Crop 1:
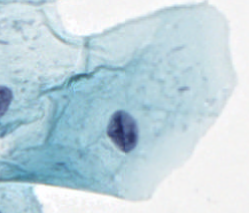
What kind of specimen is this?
Cervical cytology, Papanicolaou stain.
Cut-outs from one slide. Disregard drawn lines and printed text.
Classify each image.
Seen here: intermediate squamous cell(s) (category: normal cellular component).
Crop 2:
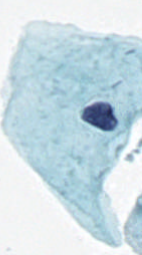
Read as intermediate squamous cell(s).